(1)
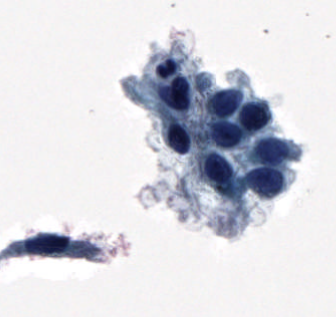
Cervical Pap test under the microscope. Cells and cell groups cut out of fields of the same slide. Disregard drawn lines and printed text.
{"finding": "squamous cell(s) with repair", "category": "non-neoplastic finding"}
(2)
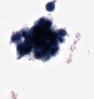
{"finding": "ASC-H", "category": "epithelial cell abnormality, squamous"}
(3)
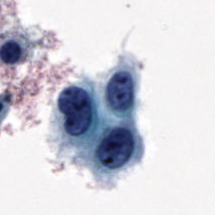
{"finding": "HSIL", "category": "epithelial cell abnormality, squamous"}
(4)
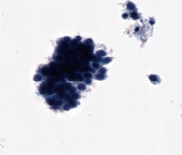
{"finding": "basal cell(s)", "category": "normal cellular component"}